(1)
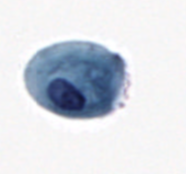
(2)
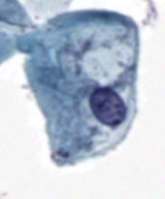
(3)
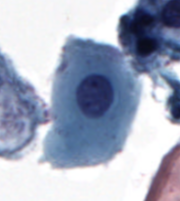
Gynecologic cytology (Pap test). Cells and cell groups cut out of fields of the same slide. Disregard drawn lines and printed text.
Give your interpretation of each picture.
Image 1: squamous metaplasia
Image 2: intermediate squamous cell(s)
Image 3: squamous metaplasia